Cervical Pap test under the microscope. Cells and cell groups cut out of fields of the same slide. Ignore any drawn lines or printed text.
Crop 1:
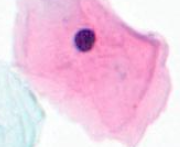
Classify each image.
Interpretation: superficial squamous cell(s).
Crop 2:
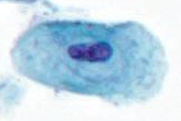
The finding here is squamous metaplasia.
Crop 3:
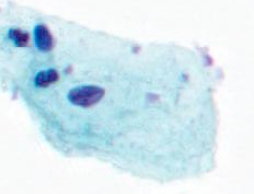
Seen here: superficial squamous cell(s) (category: normal cellular component).
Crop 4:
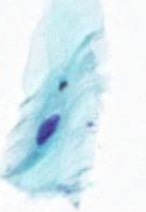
Superficial squamous cell(s).